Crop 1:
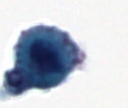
Papanicolaou-stained cervical cytology.
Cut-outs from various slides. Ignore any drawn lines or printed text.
Read as parabasal cell(s).
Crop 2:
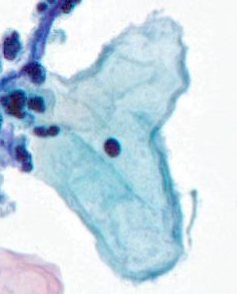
Superficial squamous cell(s).
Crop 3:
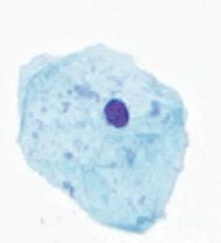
Read as intermediate squamous cell(s).
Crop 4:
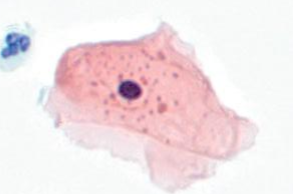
This shows superficial squamous cell(s).
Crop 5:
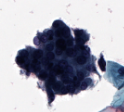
Endocervical cell(s). Category: normal cellular component.
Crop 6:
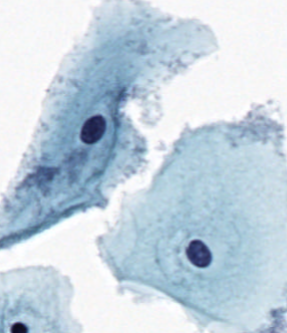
Intermediate squamous cell(s).
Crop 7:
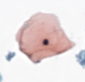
The finding here is superficial squamous cell(s).
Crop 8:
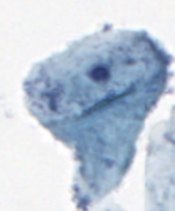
Superficial squamous cell(s). Category: normal cellular component.